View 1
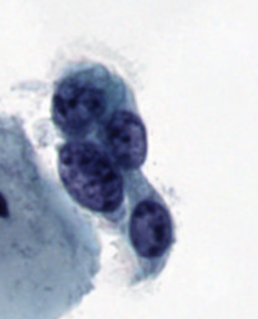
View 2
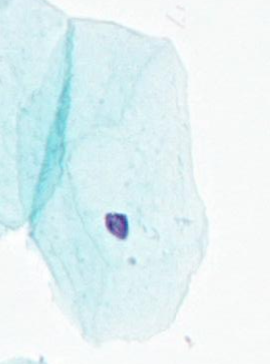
Pap test, light microscopy.
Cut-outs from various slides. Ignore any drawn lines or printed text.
View 1: atypical endocervical cells, favor neoplastic
View 2: superficial squamous cell(s)